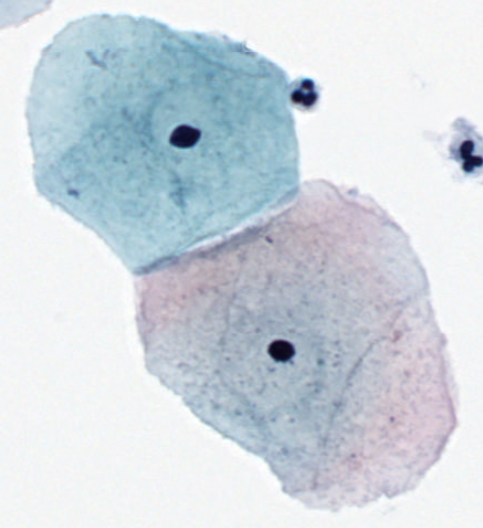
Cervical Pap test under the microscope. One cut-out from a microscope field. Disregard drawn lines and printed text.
{"finding": "superficial squamous cell(s)", "category": "normal cellular component"}